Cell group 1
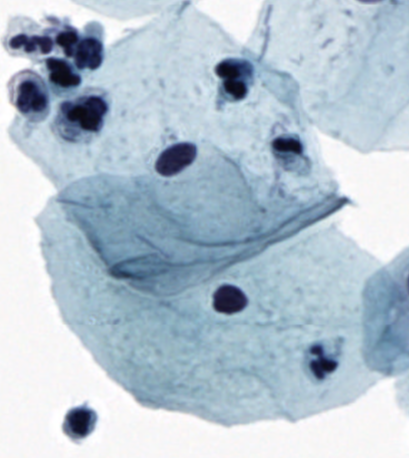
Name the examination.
Pap test, light microscopy.
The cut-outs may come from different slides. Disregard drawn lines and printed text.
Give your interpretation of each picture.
This shows superficial squamous cell(s).
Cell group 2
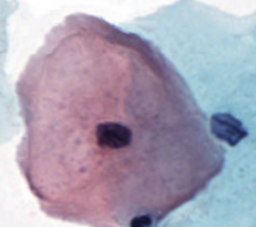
Superficial squamous cell(s).
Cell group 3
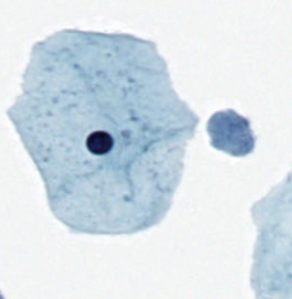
Read as superficial squamous cell(s).